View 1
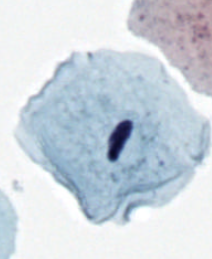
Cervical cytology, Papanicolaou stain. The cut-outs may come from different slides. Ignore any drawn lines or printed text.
{"finding": "superficial squamous cell(s)", "category": "normal cellular component"}
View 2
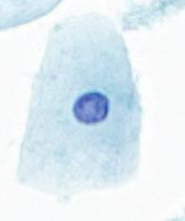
{"finding": "intermediate squamous cell(s)", "category": "normal cellular component"}
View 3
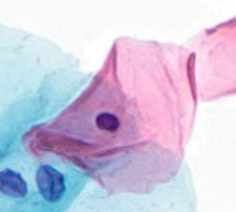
{"finding": "superficial squamous cell(s)", "category": "normal cellular component"}
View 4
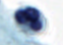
{"finding": "neutrophil(s)"}
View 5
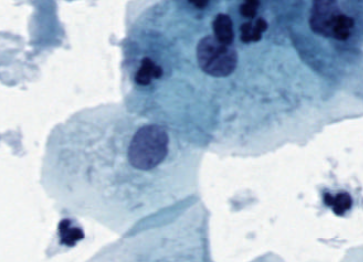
{"finding": "intermediate squamous cell(s)", "category": "normal cellular component"}
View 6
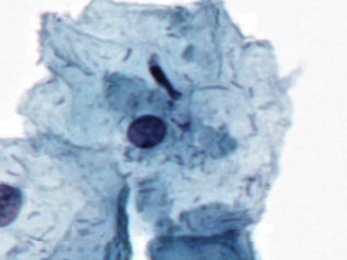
{"finding": "intermediate squamous cell(s)", "category": "normal cellular component"}